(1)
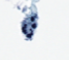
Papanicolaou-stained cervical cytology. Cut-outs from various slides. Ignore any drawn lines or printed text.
{"finding": "neutrophil(s)"}
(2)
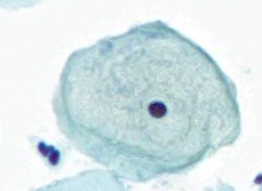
{"finding": "superficial squamous cell(s)", "category": "normal cellular component"}
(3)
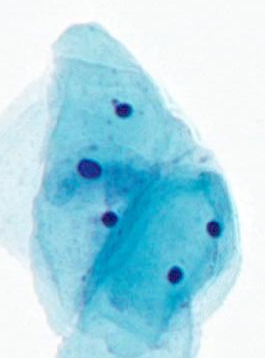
{"finding": "intermediate squamous cell(s)", "category": "normal cellular component"}
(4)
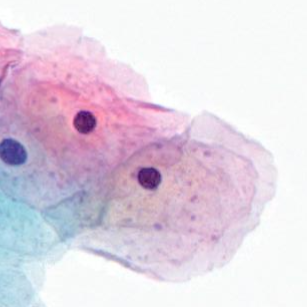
{"finding": "superficial squamous cell(s)", "category": "normal cellular component"}